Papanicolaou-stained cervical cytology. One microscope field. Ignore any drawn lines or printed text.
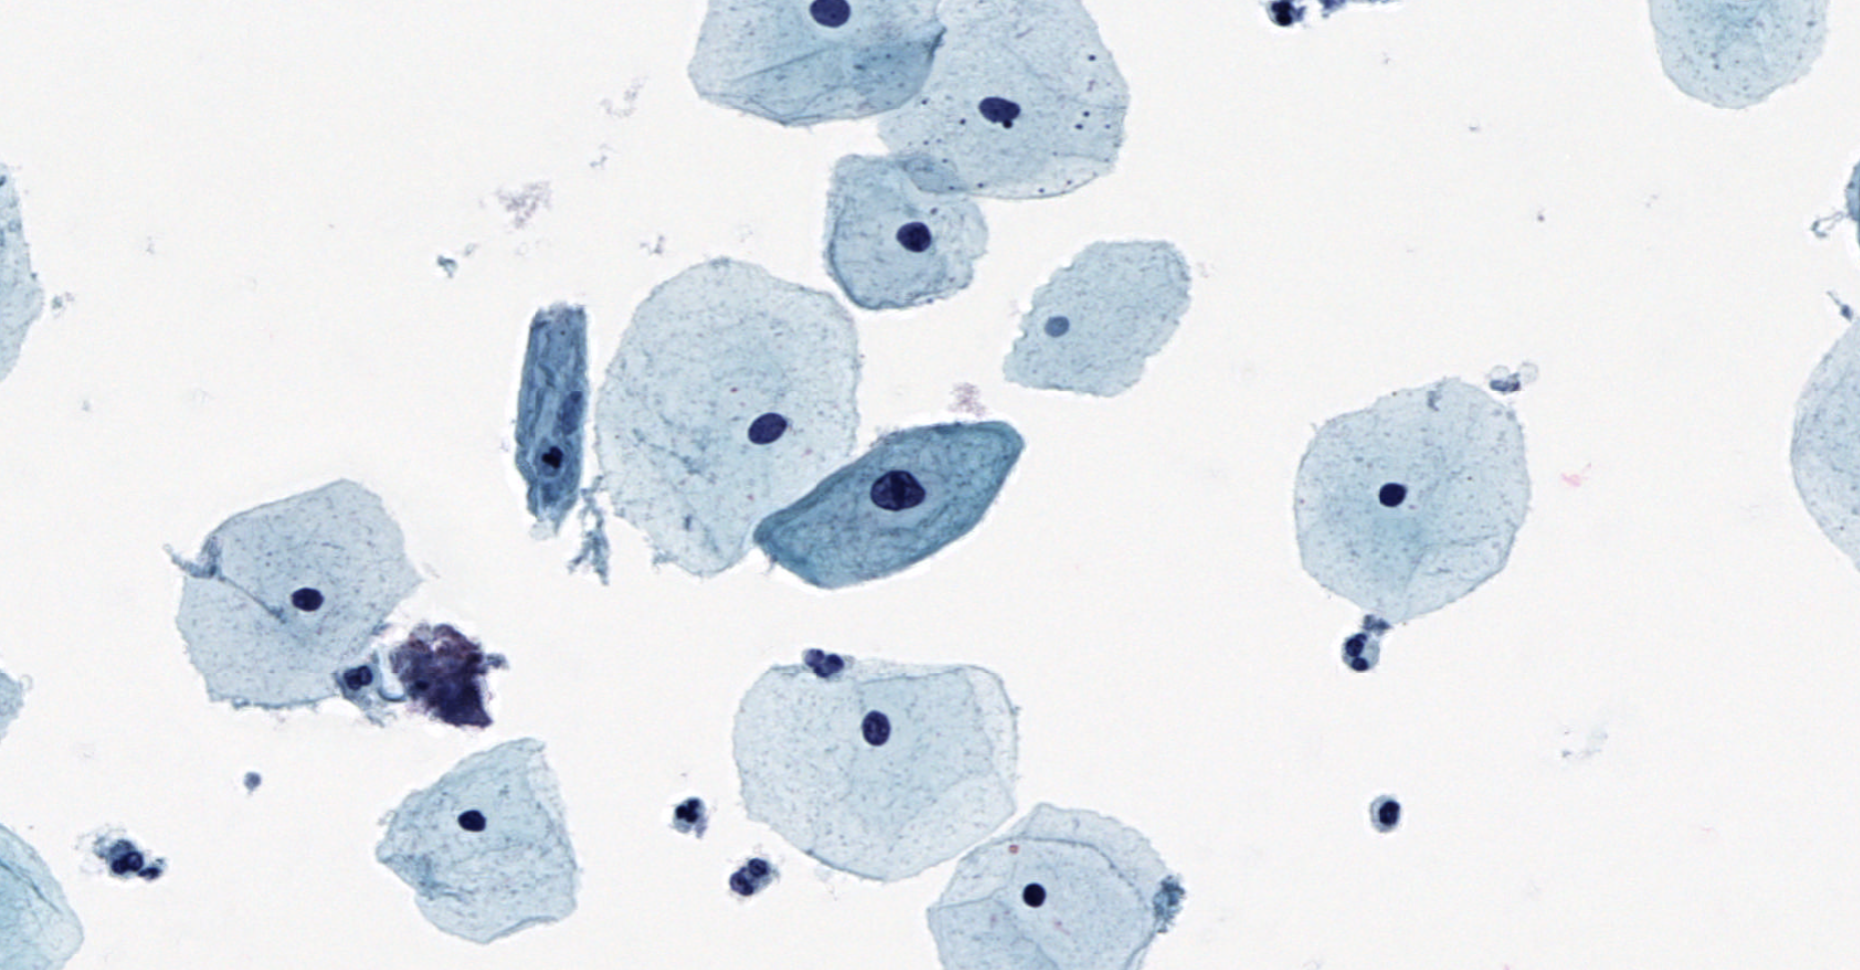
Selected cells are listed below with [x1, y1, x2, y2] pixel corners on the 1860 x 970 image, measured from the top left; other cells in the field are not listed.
- [159, 499, 590, 960]: superficial squamous cell(s)
- [658, 783, 723, 860]: polymorphonuclear neutrophil(s)
- [690, 0, 1189, 294]: superficial squamous cell(s)
- [730, 401, 1112, 628]: intermediate squamous cell(s)
- [741, 657, 1053, 923]: intermediate squamous cell(s)
- [1250, 0, 1375, 71]: polymorphonuclear neutrophil(s)
- [1285, 353, 1676, 637]: superficial squamous cell(s)
- [1311, 757, 1458, 882]: polymorphonuclear neutrophil(s)